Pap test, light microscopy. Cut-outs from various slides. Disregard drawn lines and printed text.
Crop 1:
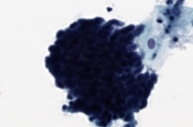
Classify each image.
Seen here: endocervical cell(s) (category: normal cellular component).
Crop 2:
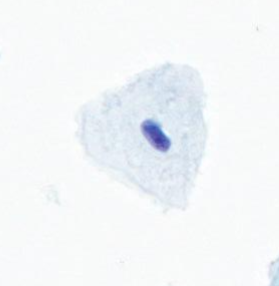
Superficial squamous cell(s).